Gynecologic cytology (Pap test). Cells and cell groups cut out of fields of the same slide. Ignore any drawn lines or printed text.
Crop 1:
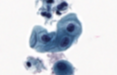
This shows low-grade squamous intraepithelial lesion (LSIL).
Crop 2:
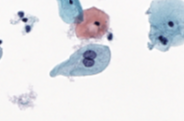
This shows low-grade squamous intraepithelial lesion (LSIL).